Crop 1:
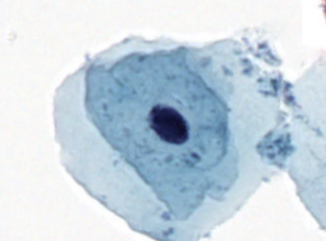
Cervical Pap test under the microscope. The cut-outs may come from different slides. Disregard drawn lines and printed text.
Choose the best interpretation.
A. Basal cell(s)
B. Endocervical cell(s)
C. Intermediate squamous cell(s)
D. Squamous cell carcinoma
C. Intermediate squamous cell(s)
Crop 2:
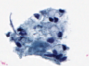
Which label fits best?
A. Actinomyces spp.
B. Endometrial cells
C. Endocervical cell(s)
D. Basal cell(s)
C. Endocervical cell(s)
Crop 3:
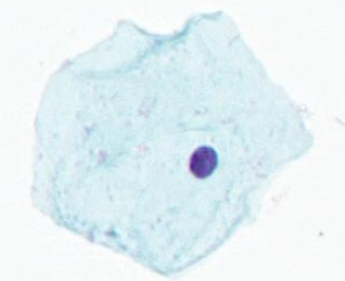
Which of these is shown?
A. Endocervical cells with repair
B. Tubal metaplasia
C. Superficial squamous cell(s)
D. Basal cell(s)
C. Superficial squamous cell(s)